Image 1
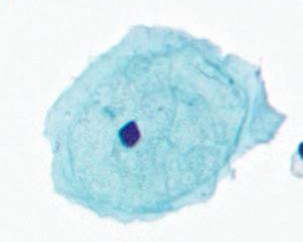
Cervical Pap test under the microscope.
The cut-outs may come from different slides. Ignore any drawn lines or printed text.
Seen here: superficial squamous cell(s) (category: normal cellular component).
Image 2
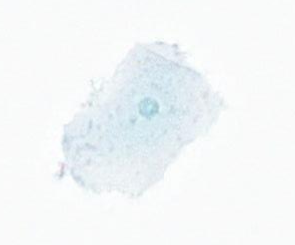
The finding here is superficial squamous cell(s).
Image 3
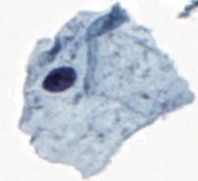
Seen here: intermediate squamous cell(s) (category: normal cellular component).
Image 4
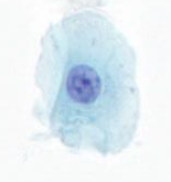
Intermediate squamous cell(s).
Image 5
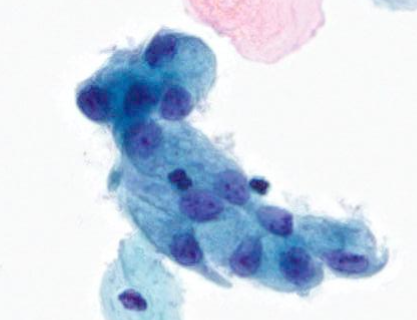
Endocervical cells with repair. Category: non-neoplastic finding.